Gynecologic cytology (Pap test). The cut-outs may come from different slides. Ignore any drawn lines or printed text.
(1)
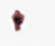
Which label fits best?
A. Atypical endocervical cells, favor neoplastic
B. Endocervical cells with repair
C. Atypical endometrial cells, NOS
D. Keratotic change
D. Keratotic change
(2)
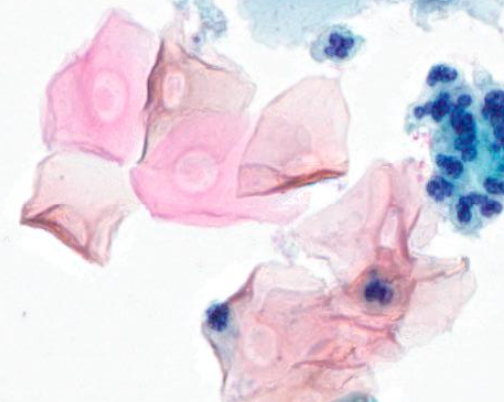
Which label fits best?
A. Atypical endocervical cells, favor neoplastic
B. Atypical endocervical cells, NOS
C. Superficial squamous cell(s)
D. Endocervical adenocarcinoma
C. Superficial squamous cell(s)